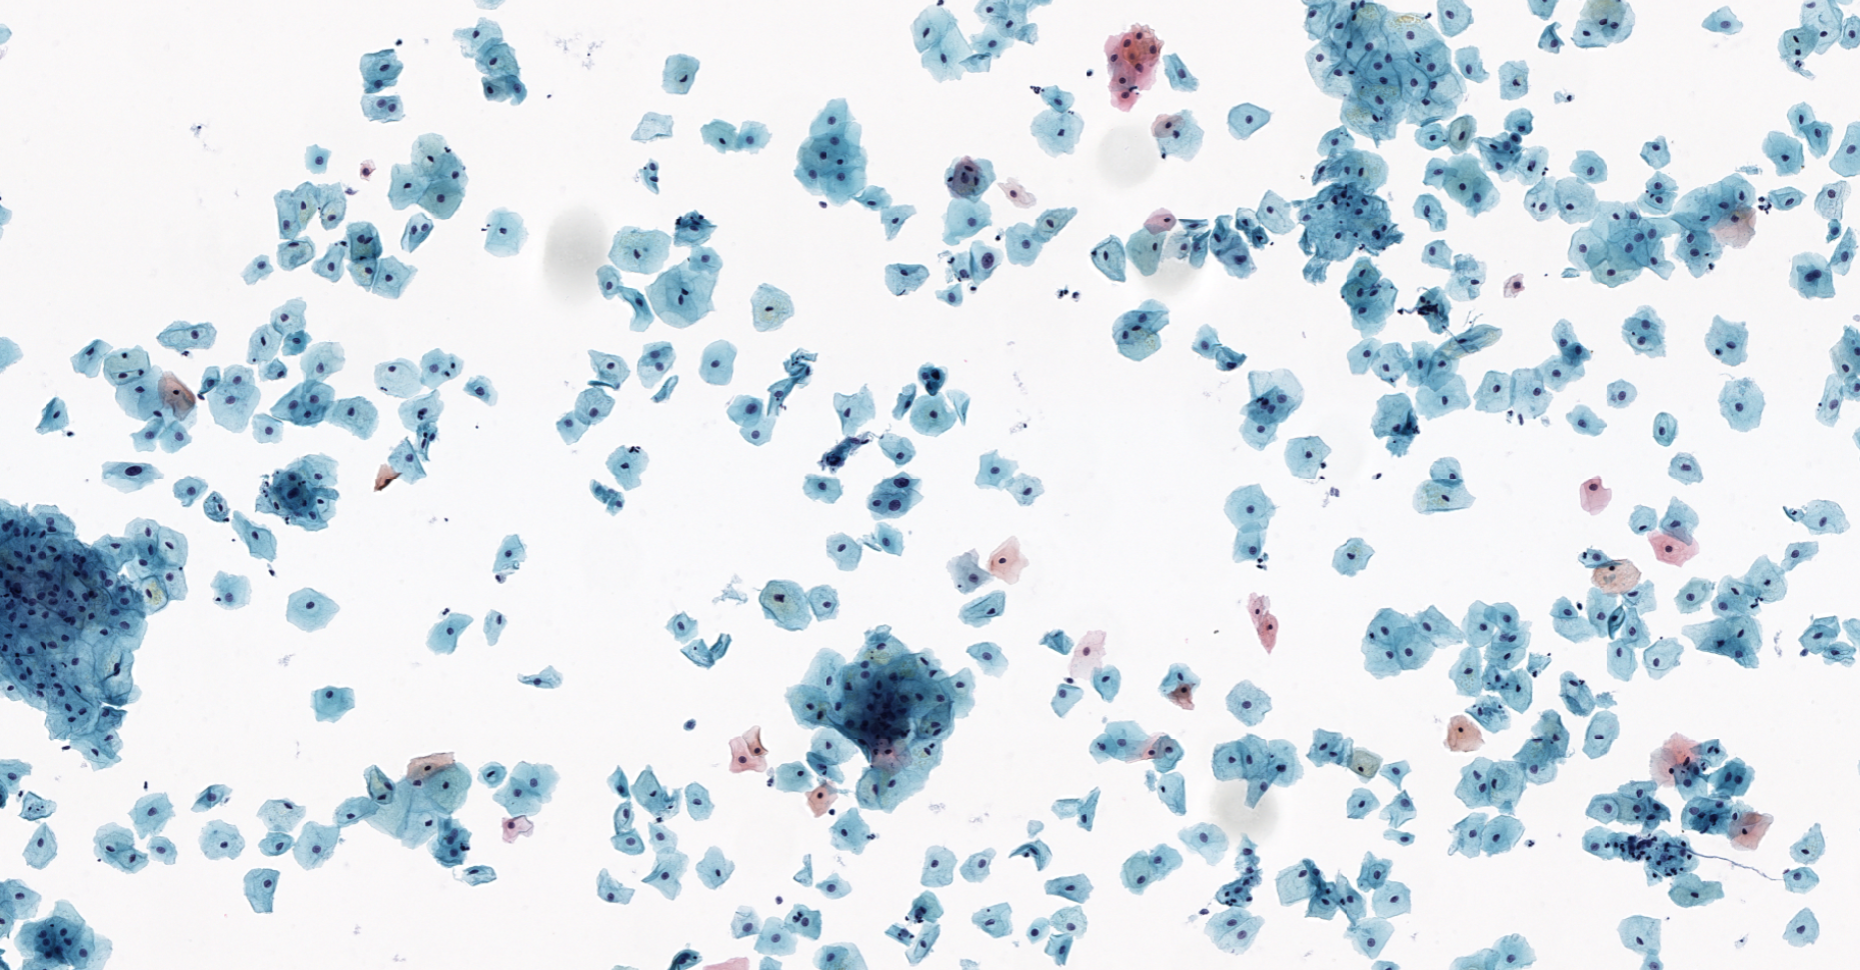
Pap test, light microscopy.
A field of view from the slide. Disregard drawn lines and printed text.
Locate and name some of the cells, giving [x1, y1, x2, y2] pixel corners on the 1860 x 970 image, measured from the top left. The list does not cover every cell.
Atypical squamous cells of undetermined significance (ASC-US) at [843, 445, 946, 541]
ASC-H at [910, 356, 962, 400]